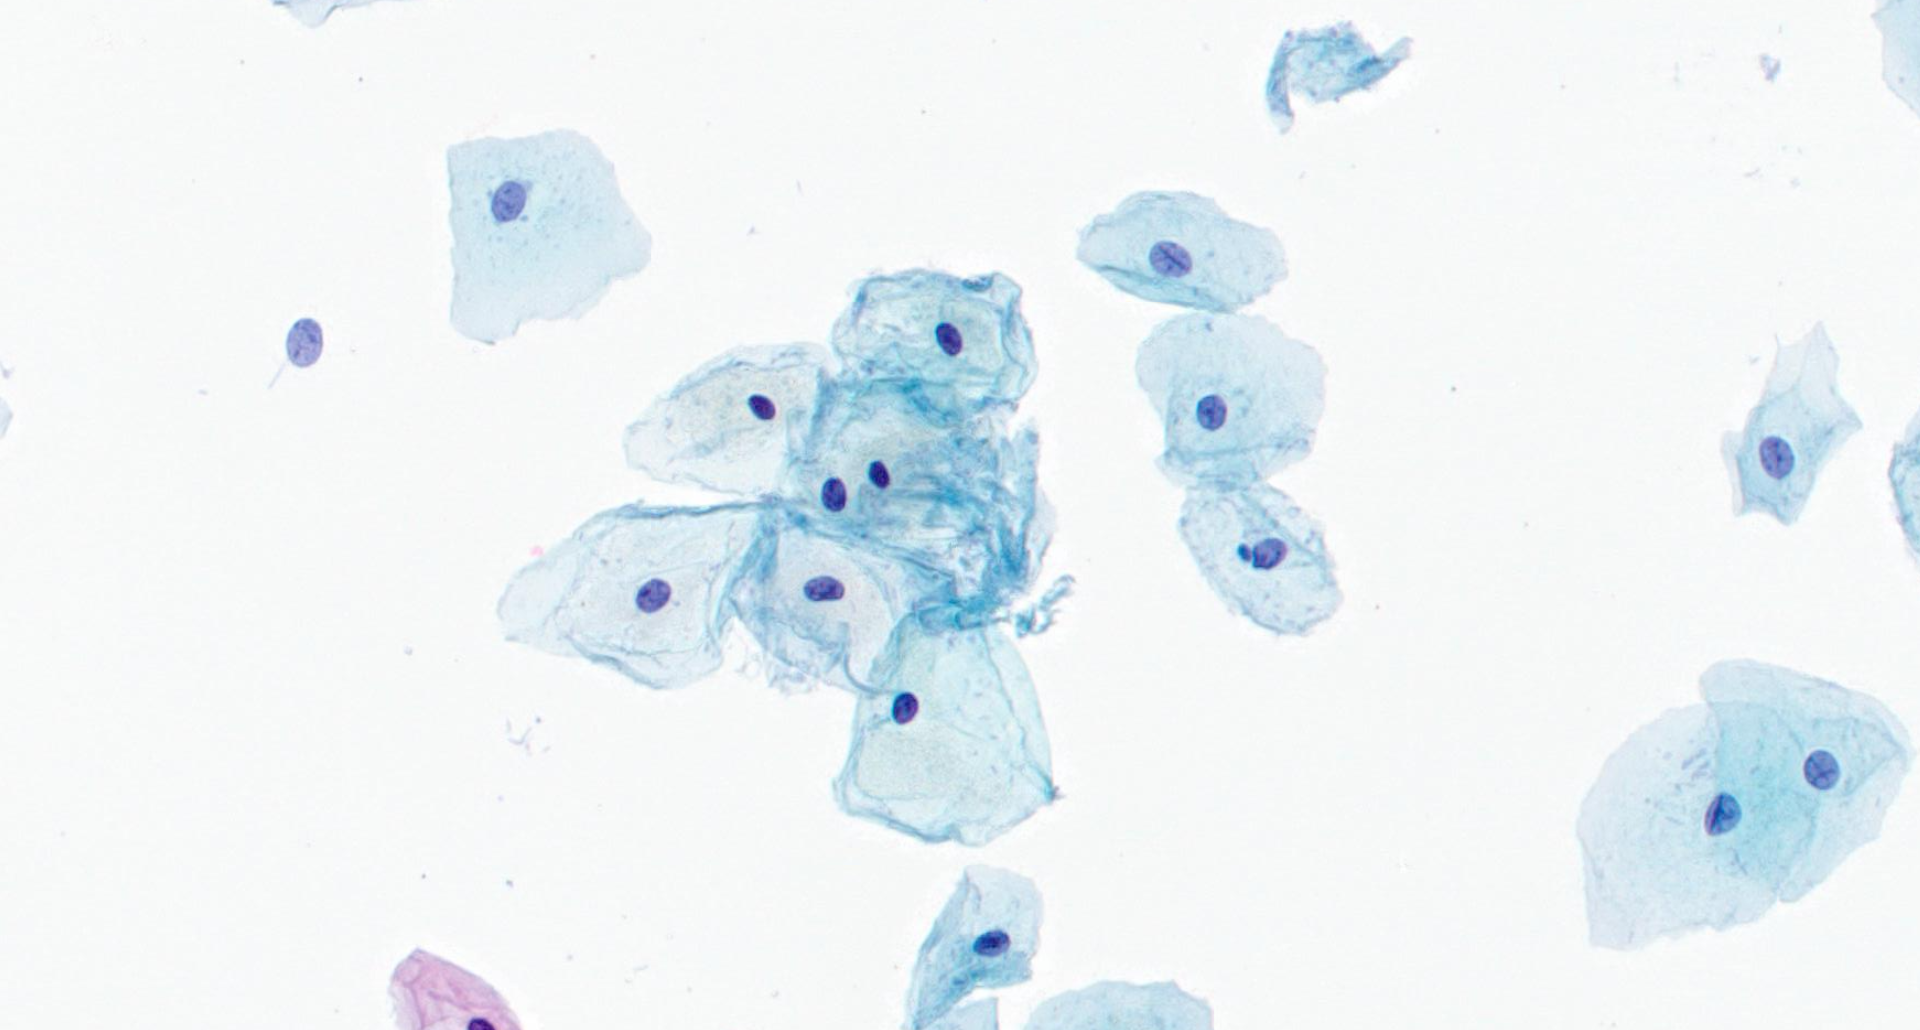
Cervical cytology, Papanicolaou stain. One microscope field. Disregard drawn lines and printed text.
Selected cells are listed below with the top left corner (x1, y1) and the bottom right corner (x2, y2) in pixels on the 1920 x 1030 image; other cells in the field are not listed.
1. Intermediate squamous cell(s): x1=395, y1=124, x2=668, y2=367
2. Superficial squamous cell(s): x1=462, y1=248, x2=1130, y2=873
3. Intermediate squamous cell(s): x1=853, y1=866, x2=1062, y2=1026
4. Intermediate squamous cell(s): x1=1067, y1=164, x2=1401, y2=651
5. Intermediate squamous cell(s): x1=1525, y1=638, x2=1920, y2=983
6. Intermediate squamous cell(s): x1=1705, y1=302, x2=1886, y2=545